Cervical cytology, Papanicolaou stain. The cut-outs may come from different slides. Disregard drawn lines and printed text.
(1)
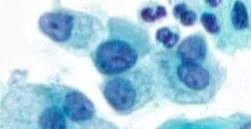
{"finding": "endocervical cell(s)", "category": "normal cellular component"}
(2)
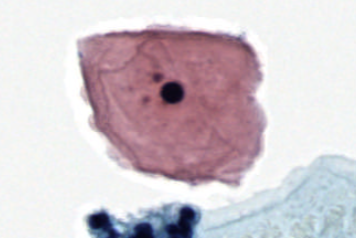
{"finding": "superficial squamous cell(s)", "category": "normal cellular component"}
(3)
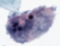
{"finding": "Gardnerella vaginalis", "category": "organism"}
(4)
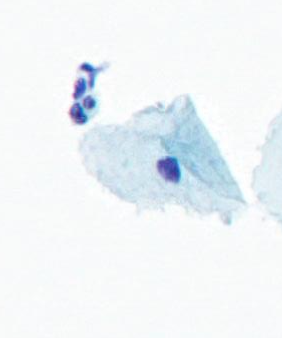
{"finding": "intermediate squamous cell(s)", "category": "normal cellular component"}
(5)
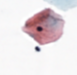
{"finding": "superficial squamous cell(s)", "category": "normal cellular component"}
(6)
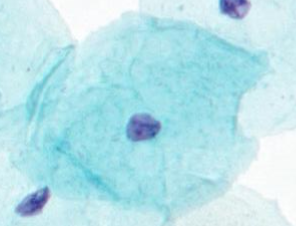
{"finding": "intermediate squamous cell(s)", "category": "normal cellular component"}